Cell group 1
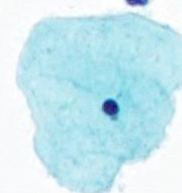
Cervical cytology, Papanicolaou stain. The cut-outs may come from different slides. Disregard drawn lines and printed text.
Superficial squamous cell(s).
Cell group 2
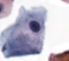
Interpretation: ASC-US.
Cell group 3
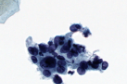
Interpretation: ASC-H.
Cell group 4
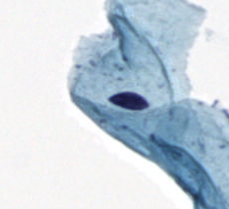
Superficial squamous cell(s). Category: normal cellular component.
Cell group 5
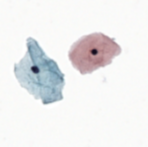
Interpretation: superficial squamous cell(s).